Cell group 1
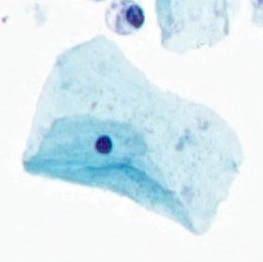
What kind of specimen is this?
Cervical cytology, Papanicolaou stain.
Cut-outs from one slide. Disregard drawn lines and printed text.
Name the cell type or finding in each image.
Read as intermediate squamous cell(s).
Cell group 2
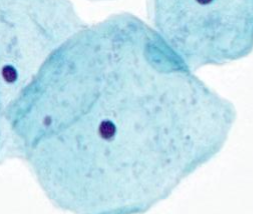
Seen here: superficial squamous cell(s) (category: normal cellular component).
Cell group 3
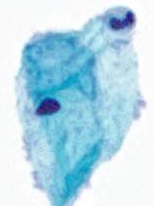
This shows shift in flora suggestive of bacterial vaginosis.
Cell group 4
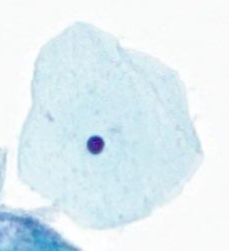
This shows intermediate squamous cell(s).
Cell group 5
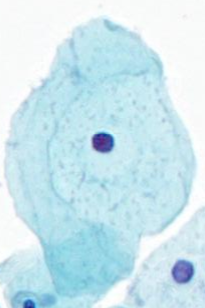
Intermediate squamous cell(s). Category: normal cellular component.
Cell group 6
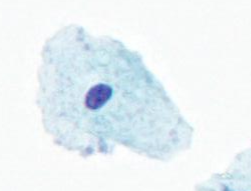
The finding here is intermediate squamous cell(s).
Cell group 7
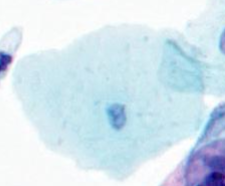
Interpretation: intermediate squamous cell(s).
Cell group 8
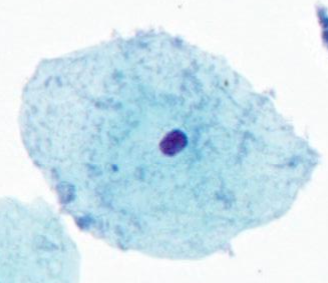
Seen here: intermediate squamous cell(s) (category: normal cellular component).